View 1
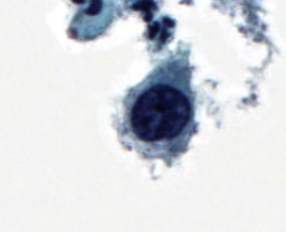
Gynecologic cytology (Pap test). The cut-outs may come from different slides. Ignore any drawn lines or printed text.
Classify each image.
This shows HSIL.
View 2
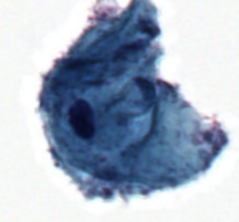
The finding here is intermediate squamous cell(s).
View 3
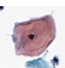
The finding here is superficial squamous cell(s).